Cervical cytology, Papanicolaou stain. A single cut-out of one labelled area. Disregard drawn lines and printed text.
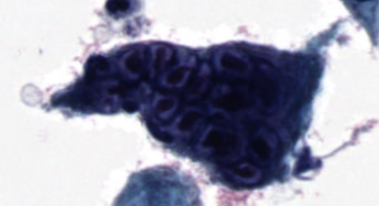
Finding: cell(s) infected with herpes simplex virus (HSV)
Category: organism